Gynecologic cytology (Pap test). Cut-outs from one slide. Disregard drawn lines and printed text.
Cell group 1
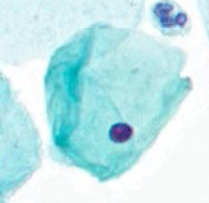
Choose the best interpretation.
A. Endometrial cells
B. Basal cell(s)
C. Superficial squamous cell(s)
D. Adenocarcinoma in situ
C. Superficial squamous cell(s)
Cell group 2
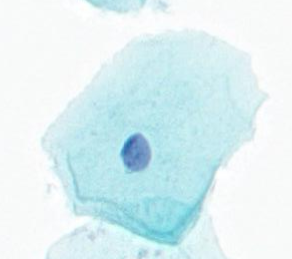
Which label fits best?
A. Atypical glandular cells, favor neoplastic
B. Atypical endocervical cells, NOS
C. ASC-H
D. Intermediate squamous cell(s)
D. Intermediate squamous cell(s)